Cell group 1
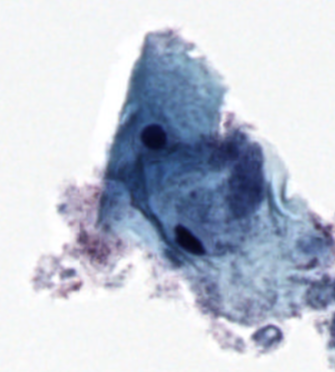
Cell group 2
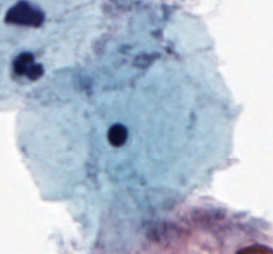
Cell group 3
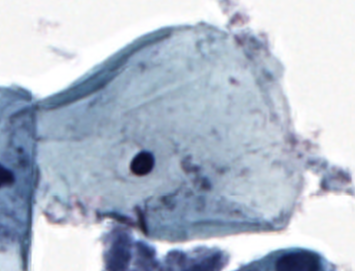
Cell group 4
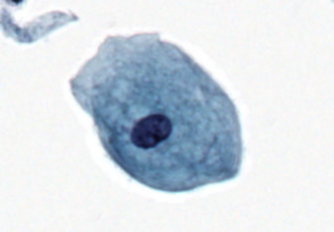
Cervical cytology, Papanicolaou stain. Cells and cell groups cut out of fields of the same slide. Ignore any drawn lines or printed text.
Cell group 1: Gardnerella vaginalis (shift in flora suggestive of bacterial vaginosis)
Cell group 2: superficial squamous cell(s)
Cell group 3: superficial squamous cell(s)
Cell group 4: intermediate squamous cell(s)